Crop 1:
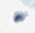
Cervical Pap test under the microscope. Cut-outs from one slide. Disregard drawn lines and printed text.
Interpretation: Trichomonas vaginalis.
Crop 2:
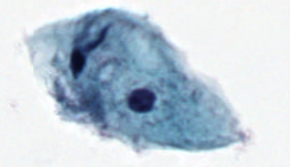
Superficial squamous cell(s). Category: normal cellular component.
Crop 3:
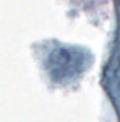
Trichomonas vaginalis. Category: organism.
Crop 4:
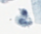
Seen here: Trichomonas vaginalis (category: organism).
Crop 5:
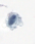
Trichomonas vaginalis.
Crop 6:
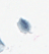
This shows Trichomonas vaginalis.